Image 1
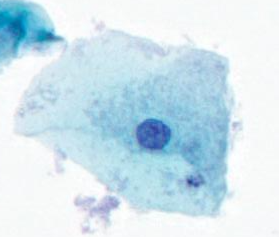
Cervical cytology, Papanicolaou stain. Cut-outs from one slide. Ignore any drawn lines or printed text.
{"finding": "intermediate squamous cell(s)", "category": "normal cellular component"}
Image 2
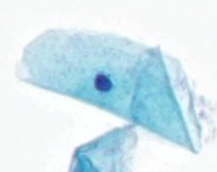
{"finding": "intermediate squamous cell(s)", "category": "normal cellular component"}
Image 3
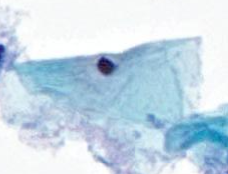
{"finding": "superficial squamous cell(s)", "category": "normal cellular component"}
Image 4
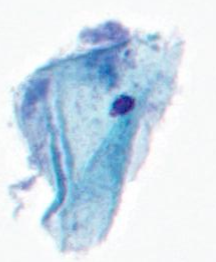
{"finding": "Gardnerella vaginalis", "category": "organism"}